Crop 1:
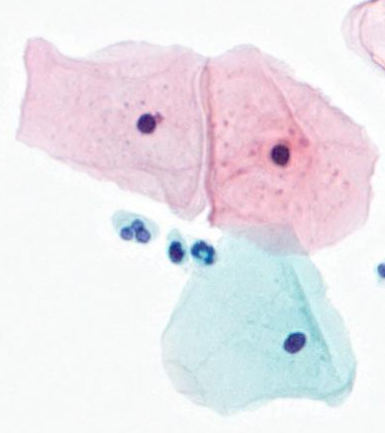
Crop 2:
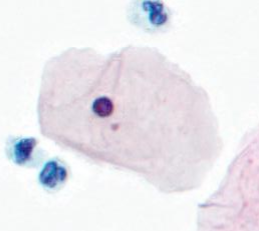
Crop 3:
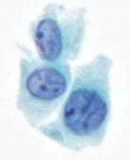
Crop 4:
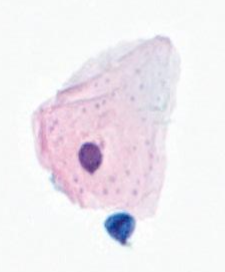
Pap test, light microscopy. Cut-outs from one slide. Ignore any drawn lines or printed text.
Crop 1: superficial squamous cell(s)
Crop 2: superficial squamous cell(s)
Crop 3: high-grade squamous intraepithelial lesion (HSIL)
Crop 4: superficial squamous cell(s)